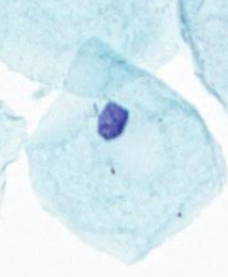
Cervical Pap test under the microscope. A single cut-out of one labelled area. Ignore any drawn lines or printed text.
Interpretation: superficial squamous cell(s).